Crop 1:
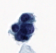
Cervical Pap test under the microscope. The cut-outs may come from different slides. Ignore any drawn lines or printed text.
Finding: high-grade squamous intraepithelial lesion (HSIL)
Category: epithelial cell abnormality, squamous
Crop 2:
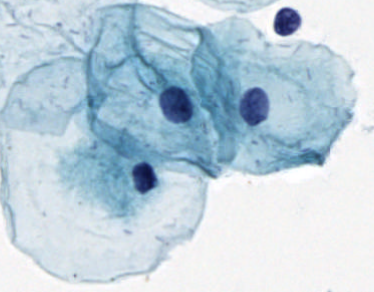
Finding: intermediate squamous cell(s)
Category: normal cellular component
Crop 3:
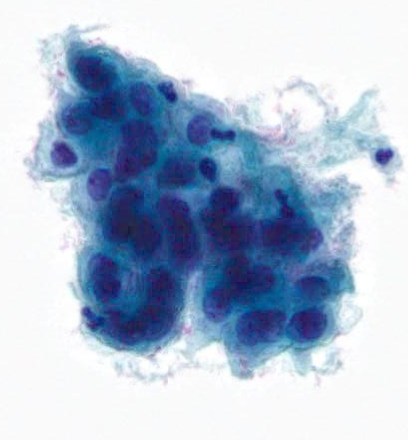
Finding: high-grade squamous intraepithelial lesion (HSIL)
Category: epithelial cell abnormality, squamous
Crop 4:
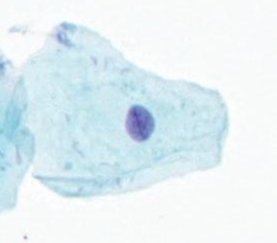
Finding: intermediate squamous cell(s)
Category: normal cellular component